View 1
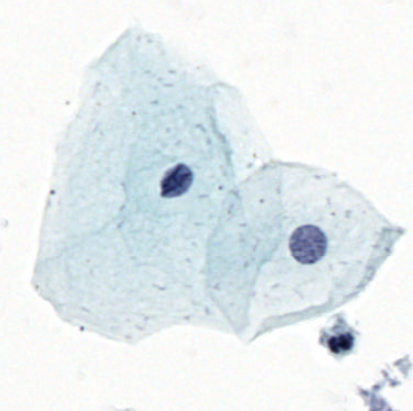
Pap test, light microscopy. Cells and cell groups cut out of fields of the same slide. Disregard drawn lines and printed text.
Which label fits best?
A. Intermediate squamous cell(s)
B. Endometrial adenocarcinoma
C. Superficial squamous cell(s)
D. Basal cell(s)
A. Intermediate squamous cell(s)
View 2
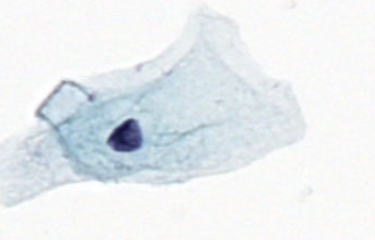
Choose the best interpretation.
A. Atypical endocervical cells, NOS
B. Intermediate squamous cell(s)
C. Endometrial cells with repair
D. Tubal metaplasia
B. Intermediate squamous cell(s)